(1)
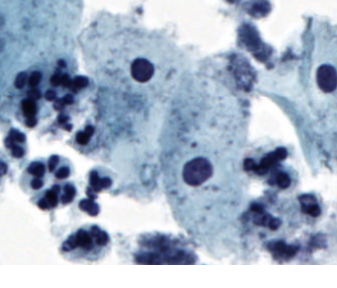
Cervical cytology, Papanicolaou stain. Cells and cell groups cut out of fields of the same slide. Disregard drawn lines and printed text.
Read as intermediate squamous cell(s).
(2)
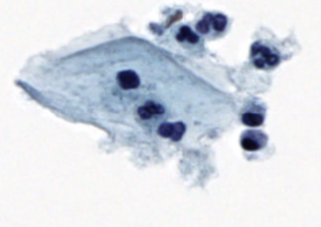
Read as intermediate squamous cell(s).
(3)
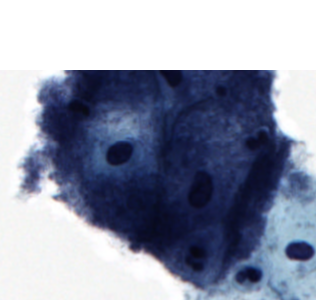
Seen here: Gardnerella vaginalis (shift in flora suggestive of bacterial vaginosis) (category: organism).